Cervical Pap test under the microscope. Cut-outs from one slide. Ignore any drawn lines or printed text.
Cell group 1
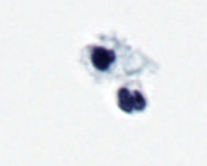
Finding: polymorphonuclear neutrophil(s)
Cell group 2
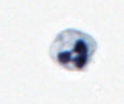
Finding: polymorphonuclear neutrophil(s)
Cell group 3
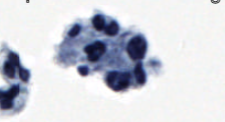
Finding: polymorphonuclear neutrophil(s)
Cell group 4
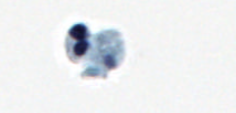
Finding: polymorphonuclear neutrophil(s)
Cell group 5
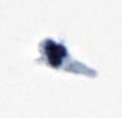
Finding: polymorphonuclear neutrophil(s)